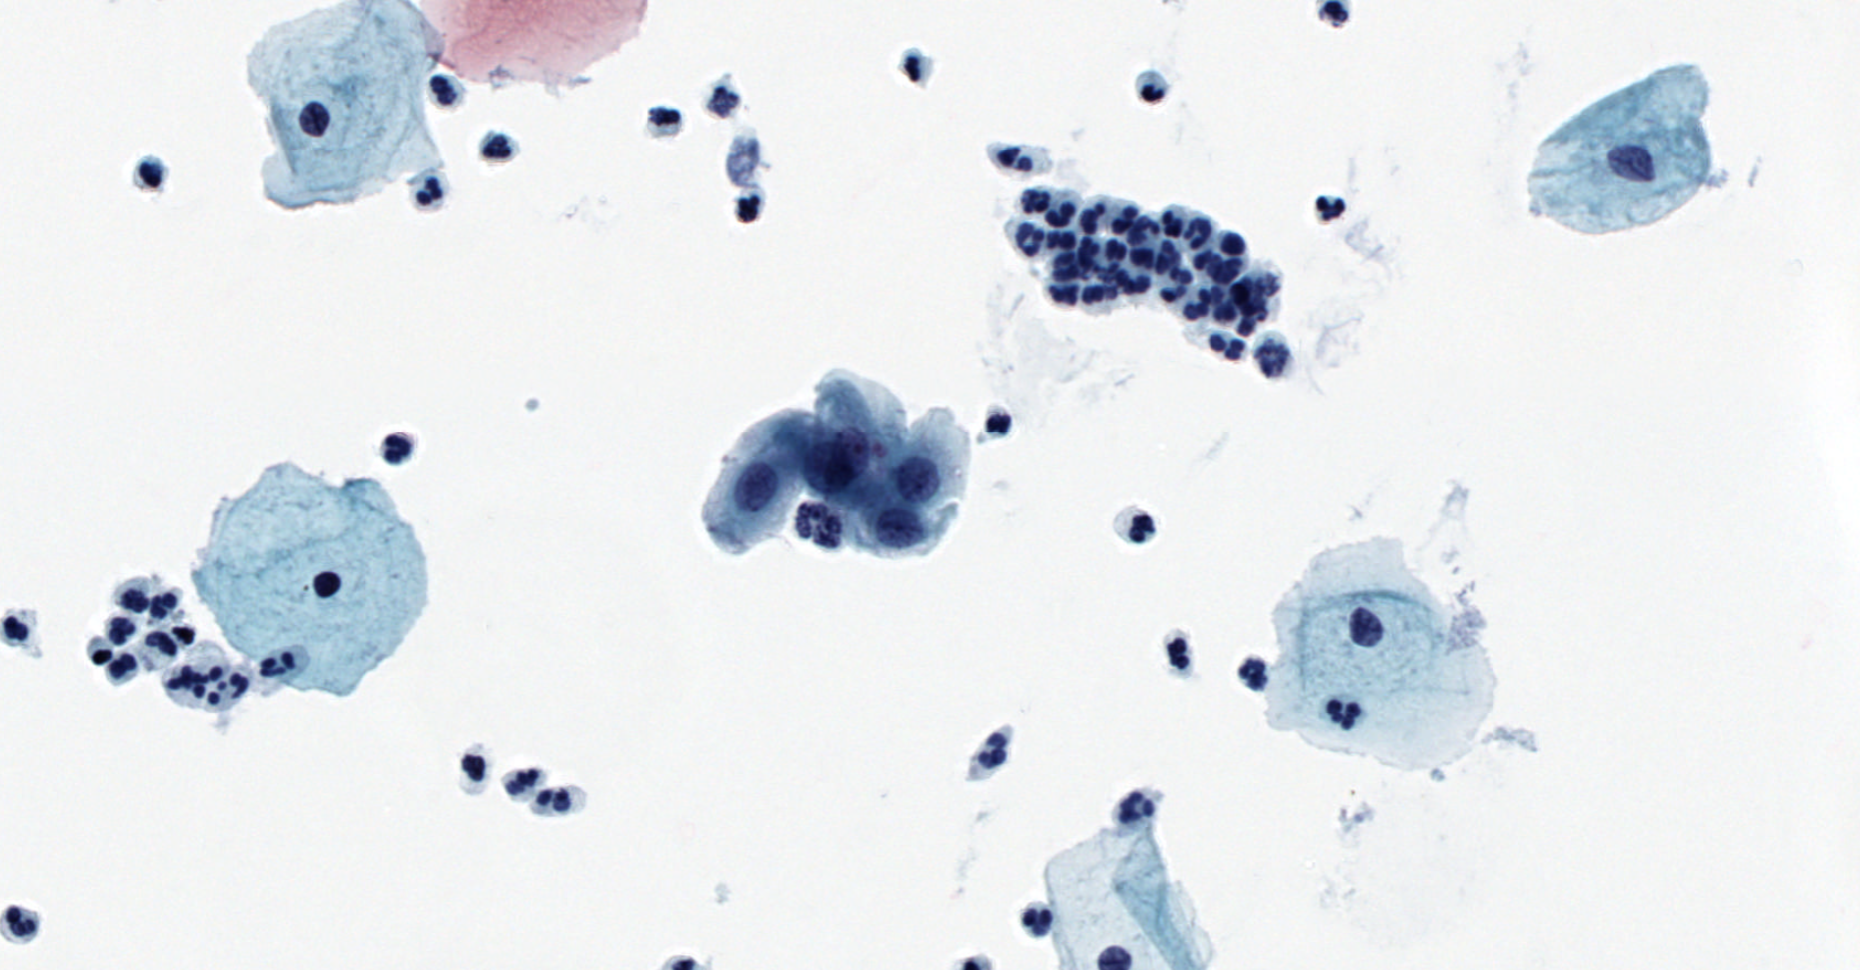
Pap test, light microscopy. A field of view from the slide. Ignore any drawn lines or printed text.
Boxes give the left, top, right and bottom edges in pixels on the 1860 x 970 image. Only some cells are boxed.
1. Superficial squamous cell(s): left=146, top=427, right=444, bottom=707
2. Intermediate squamous cell(s): left=159, top=0, right=603, bottom=222
3. Parabasal cell(s): left=601, top=351, right=1093, bottom=646
4. Intermediate squamous cell(s): left=1254, top=512, right=1558, bottom=768
5. Intermediate squamous cell(s): left=1497, top=53, right=1803, bottom=324